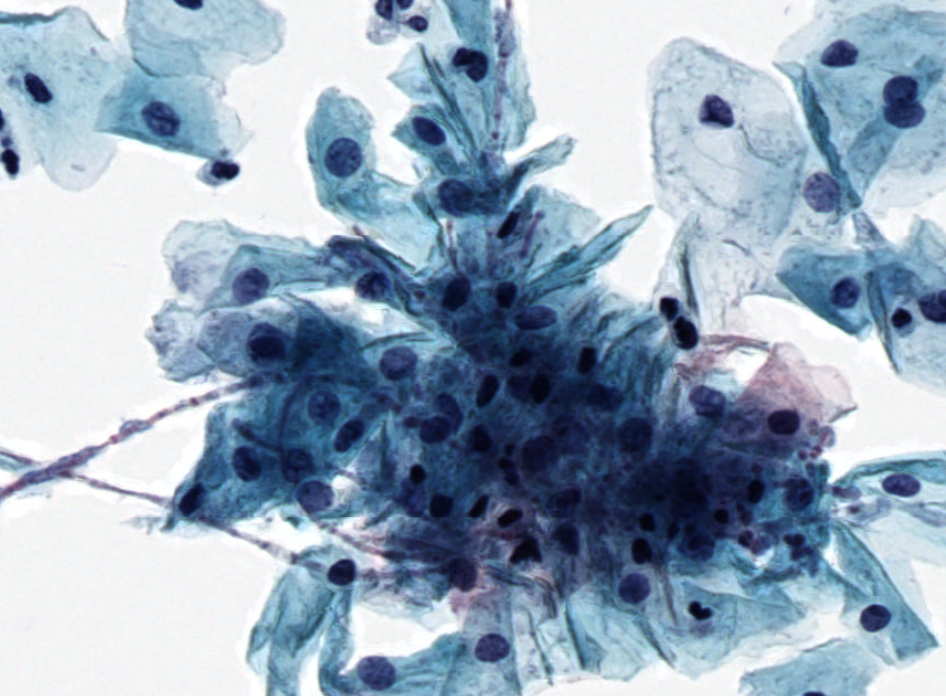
Papanicolaou-stained cervical cytology.
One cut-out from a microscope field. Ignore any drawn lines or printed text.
{"finding": "Candida spp.", "category": "organism"}